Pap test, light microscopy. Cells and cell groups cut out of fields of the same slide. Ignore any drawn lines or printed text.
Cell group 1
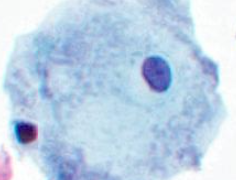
Finding: shift in flora suggestive of bacterial vaginosis
Category: organism
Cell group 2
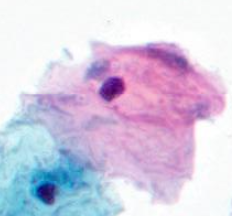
Finding: superficial squamous cell(s)
Category: normal cellular component
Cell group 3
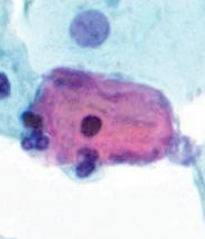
Finding: superficial squamous cell(s)
Category: normal cellular component
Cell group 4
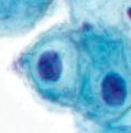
Finding: intermediate squamous cell(s)
Category: normal cellular component
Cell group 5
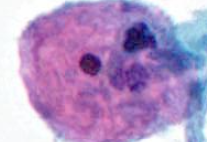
Finding: superficial squamous cell(s)
Category: normal cellular component
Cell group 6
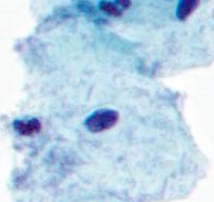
Finding: superficial squamous cell(s)
Category: normal cellular component
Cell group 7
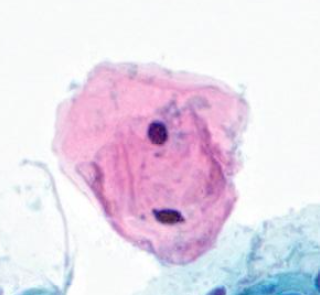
Finding: superficial squamous cell(s)
Category: normal cellular component
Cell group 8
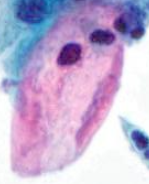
Finding: superficial squamous cell(s)
Category: normal cellular component